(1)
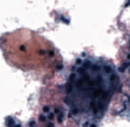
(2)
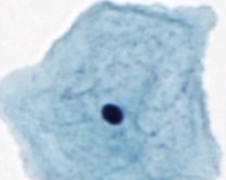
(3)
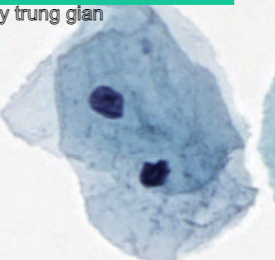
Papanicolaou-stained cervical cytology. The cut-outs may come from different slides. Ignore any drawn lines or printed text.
Image 1: shift in flora suggestive of bacterial vaginosis
Image 2: superficial squamous cell(s)
Image 3: intermediate squamous cell(s)